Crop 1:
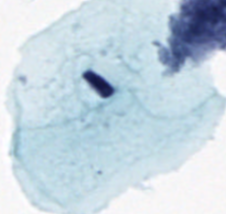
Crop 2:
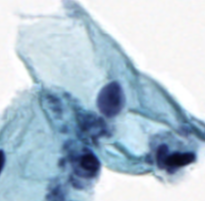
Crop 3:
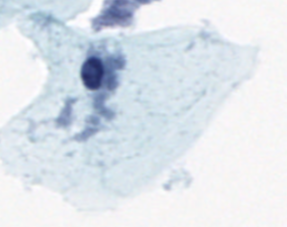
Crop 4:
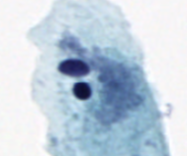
Papanicolaou-stained cervical cytology.
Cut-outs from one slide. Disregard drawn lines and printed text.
{"crop_1": "superficial squamous cell(s)", "crop_2": "intermediate squamous cell(s)", "crop_3": "superficial squamous cell(s)", "crop_4": "superficial squamous cell(s)"}